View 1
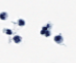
Cervical Pap test under the microscope.
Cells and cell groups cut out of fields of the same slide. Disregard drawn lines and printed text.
Finding: neutrophil(s)
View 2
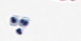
Finding: neutrophil(s)
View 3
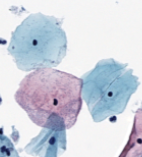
Finding: superficial squamous cell(s)
Category: normal cellular component
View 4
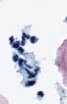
Finding: neutrophil(s)
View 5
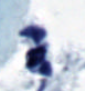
Finding: neutrophil(s)
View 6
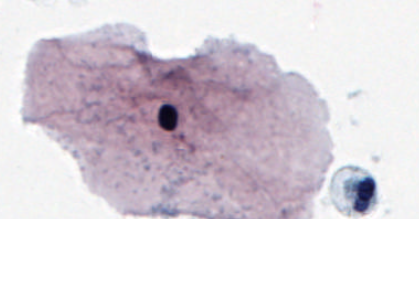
Finding: superficial squamous cell(s)
Category: normal cellular component